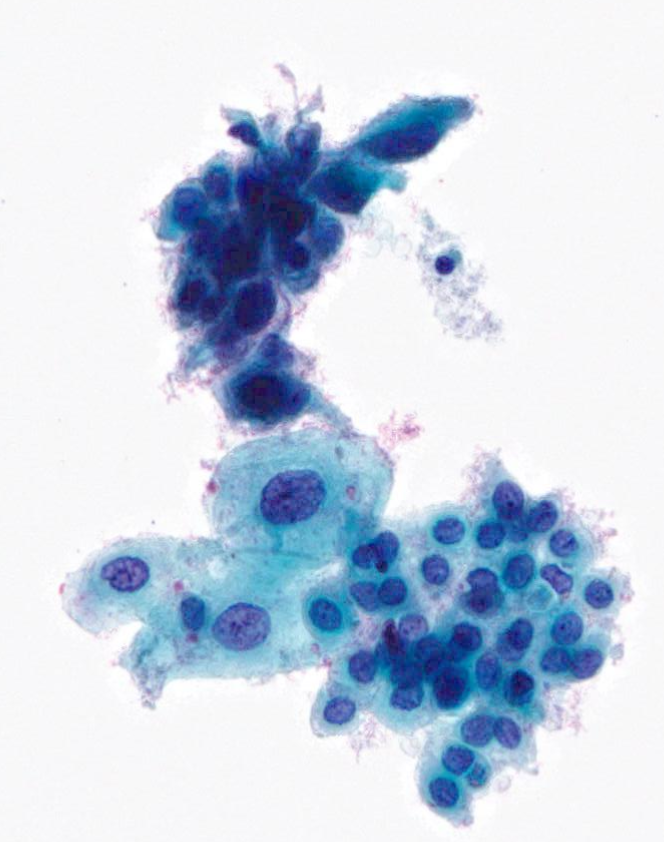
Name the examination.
Cervical cytology, Papanicolaou stain.
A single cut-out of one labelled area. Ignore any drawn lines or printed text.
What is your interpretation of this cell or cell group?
HSIL. Category: epithelial cell abnormality, squamous.